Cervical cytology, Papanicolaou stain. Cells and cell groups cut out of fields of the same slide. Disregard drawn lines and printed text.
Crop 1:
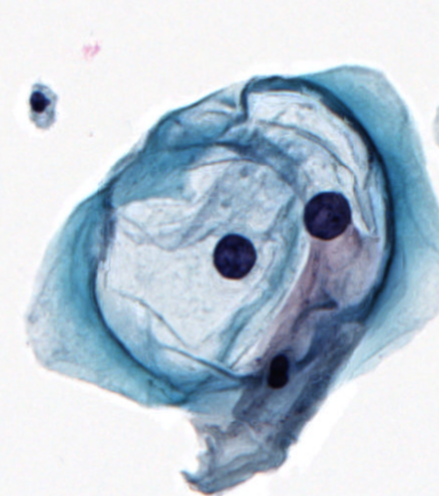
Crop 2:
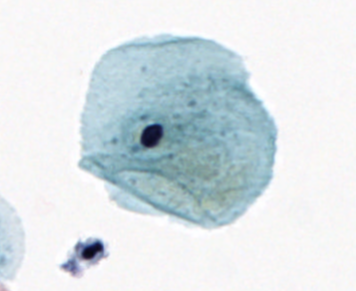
Crop 1: low-grade squamous intraepithelial lesion (LSIL)
Crop 2: superficial squamous cell(s)